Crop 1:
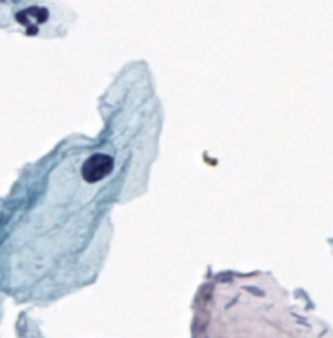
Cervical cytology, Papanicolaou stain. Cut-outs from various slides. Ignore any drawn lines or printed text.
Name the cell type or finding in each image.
Intermediate squamous cell(s).
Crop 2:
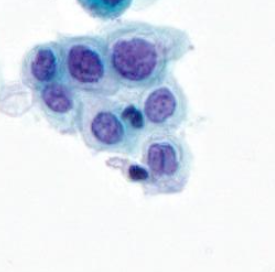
This shows high-grade squamous intraepithelial lesion (HSIL).
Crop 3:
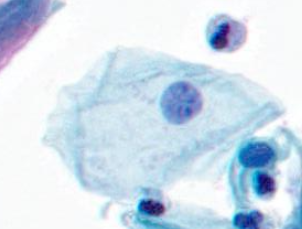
Intermediate squamous cell(s). Category: normal cellular component.
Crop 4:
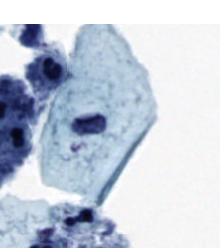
Intermediate squamous cell(s).
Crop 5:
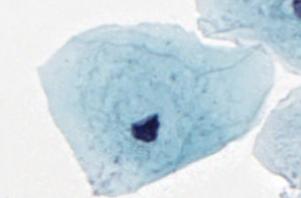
Read as superficial squamous cell(s).